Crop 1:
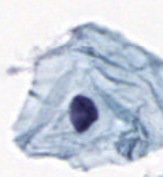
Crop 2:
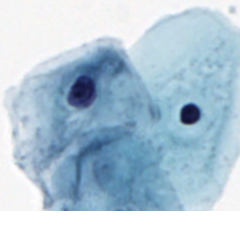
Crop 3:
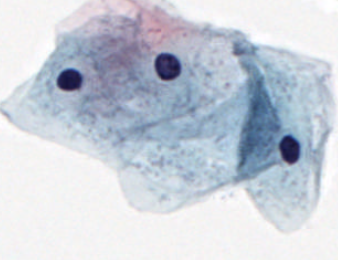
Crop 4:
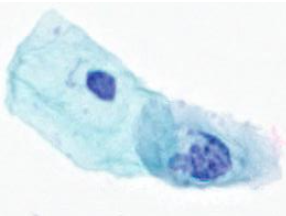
Cervical cytology, Papanicolaou stain.
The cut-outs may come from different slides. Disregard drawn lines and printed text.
Crop 1: intermediate squamous cell(s)
Crop 2: intermediate squamous cell(s)
Crop 3: intermediate squamous cell(s)
Crop 4: intermediate squamous cell(s)